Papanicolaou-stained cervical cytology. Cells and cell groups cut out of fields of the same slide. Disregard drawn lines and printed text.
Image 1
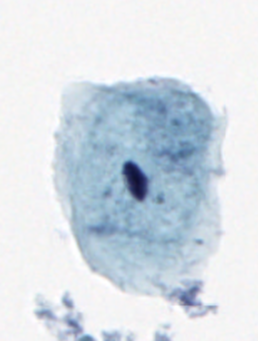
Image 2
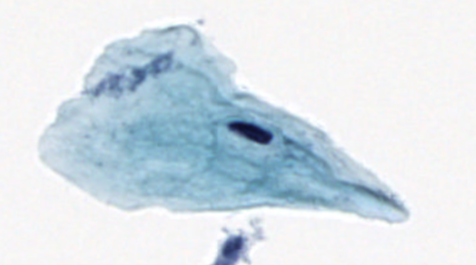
Image 1: superficial squamous cell(s)
Image 2: superficial squamous cell(s)